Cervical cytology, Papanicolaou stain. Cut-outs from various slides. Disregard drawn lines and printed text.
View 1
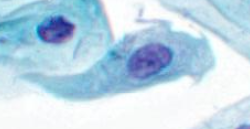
Finding: squamous metaplasia
Category: non-neoplastic finding
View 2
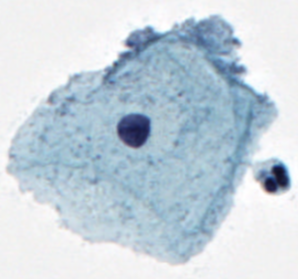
Finding: intermediate squamous cell(s)
Category: normal cellular component